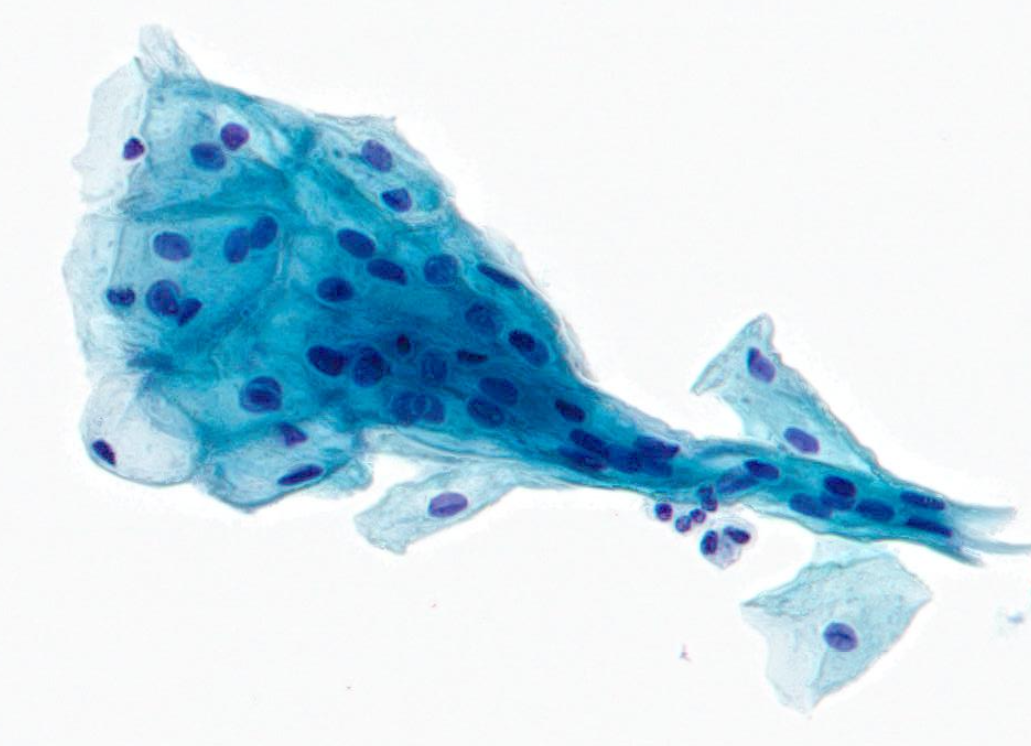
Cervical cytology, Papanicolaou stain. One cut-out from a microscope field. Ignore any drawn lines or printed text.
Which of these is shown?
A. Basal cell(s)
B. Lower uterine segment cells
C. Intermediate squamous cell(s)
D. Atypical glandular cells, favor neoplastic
C. Intermediate squamous cell(s)